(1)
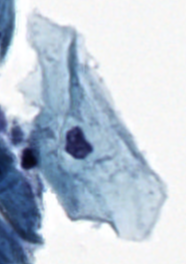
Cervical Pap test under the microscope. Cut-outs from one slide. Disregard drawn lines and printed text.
Finding: intermediate squamous cell(s)
Category: normal cellular component
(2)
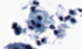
Finding: neutrophil(s)